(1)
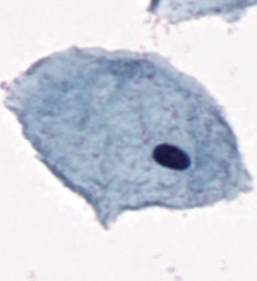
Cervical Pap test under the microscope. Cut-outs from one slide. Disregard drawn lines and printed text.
Superficial squamous cell(s).
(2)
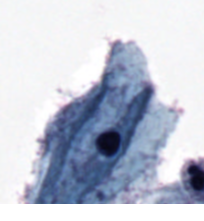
Read as superficial squamous cell(s).
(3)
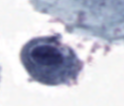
Seen here: basal cell(s) (category: normal cellular component).